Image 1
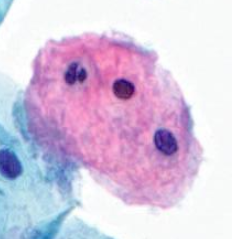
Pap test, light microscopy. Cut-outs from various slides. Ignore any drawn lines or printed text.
This shows superficial squamous cell(s).
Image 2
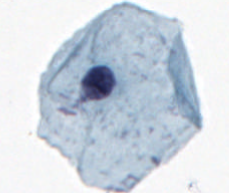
Intermediate squamous cell(s). Category: normal cellular component.
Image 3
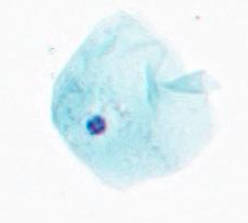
Interpretation: superficial squamous cell(s).